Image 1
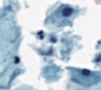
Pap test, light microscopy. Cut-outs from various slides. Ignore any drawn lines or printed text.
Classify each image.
Seen here: Trichomonas vaginalis (category: organism).
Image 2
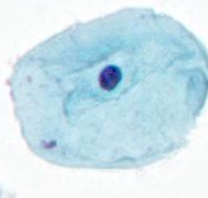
Read as intermediate squamous cell(s).
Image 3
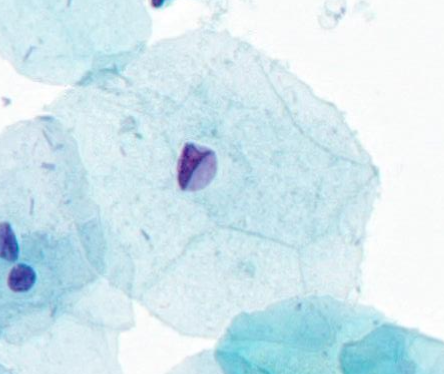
This shows intermediate squamous cell(s).
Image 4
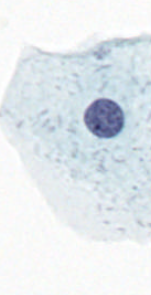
Interpretation: intermediate squamous cell(s).